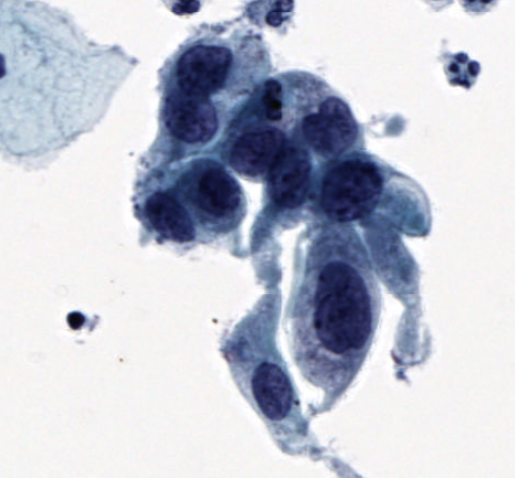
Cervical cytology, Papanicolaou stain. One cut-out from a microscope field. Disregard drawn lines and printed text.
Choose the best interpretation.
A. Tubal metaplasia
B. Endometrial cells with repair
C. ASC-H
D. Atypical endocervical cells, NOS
C. ASC-H